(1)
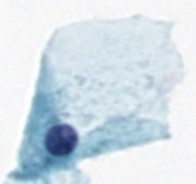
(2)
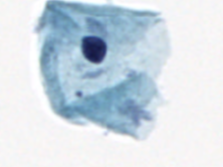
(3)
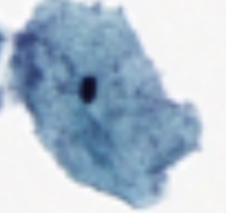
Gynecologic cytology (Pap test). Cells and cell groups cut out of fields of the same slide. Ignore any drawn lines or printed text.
Image 1: intermediate squamous cell(s)
Image 2: superficial squamous cell(s)
Image 3: shift in flora suggestive of bacterial vaginosis